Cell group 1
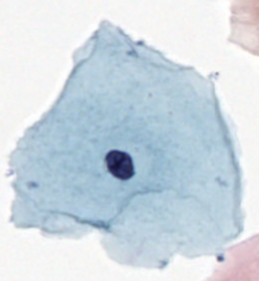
Cervical Pap test under the microscope.
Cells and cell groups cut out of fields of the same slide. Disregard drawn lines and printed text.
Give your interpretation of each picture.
Interpretation: superficial squamous cell(s).
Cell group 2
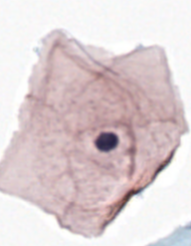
Superficial squamous cell(s).
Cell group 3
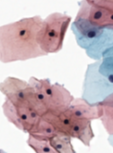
Superficial squamous cell(s).
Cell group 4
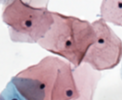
Seen here: superficial squamous cell(s) (category: normal cellular component).
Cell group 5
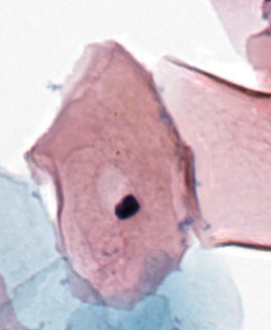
Seen here: superficial squamous cell(s) (category: normal cellular component).